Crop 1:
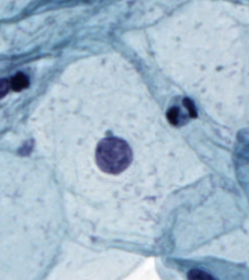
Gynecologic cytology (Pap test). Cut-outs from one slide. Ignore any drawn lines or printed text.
Finding: intermediate squamous cell(s)
Category: normal cellular component
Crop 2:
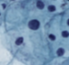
Finding: intermediate squamous cell(s)
Category: normal cellular component